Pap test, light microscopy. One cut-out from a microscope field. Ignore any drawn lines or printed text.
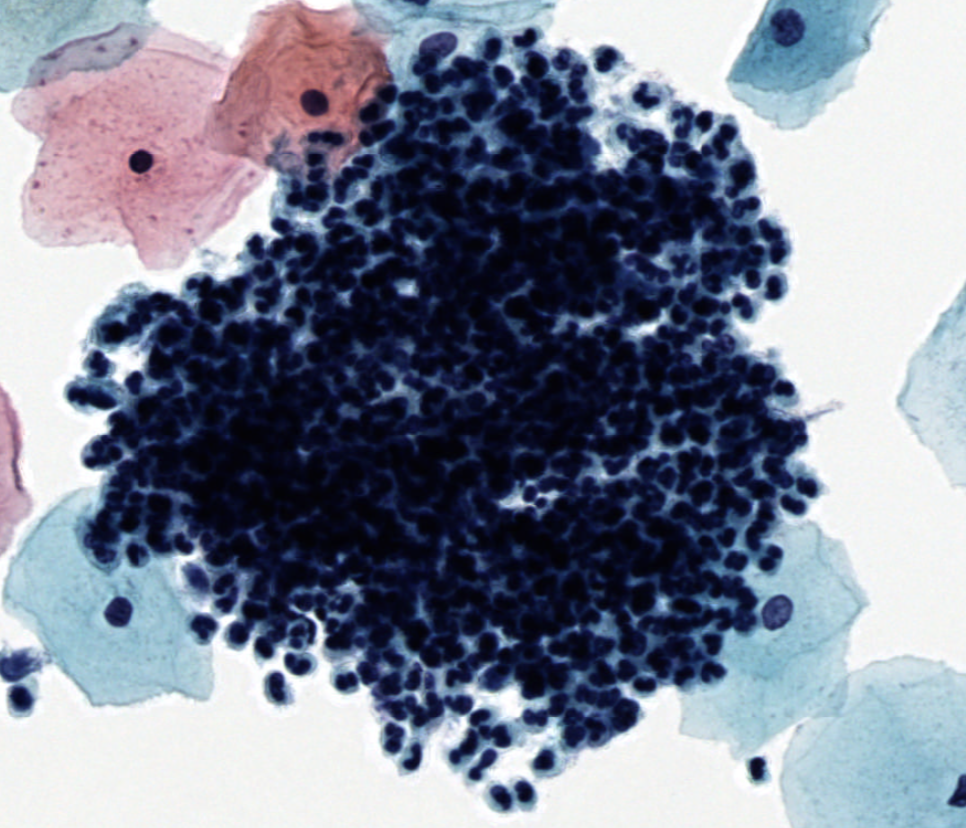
{"finding": "neutrophil(s)"}